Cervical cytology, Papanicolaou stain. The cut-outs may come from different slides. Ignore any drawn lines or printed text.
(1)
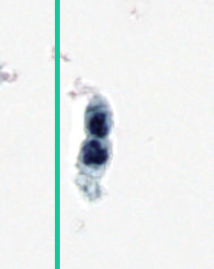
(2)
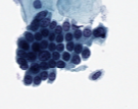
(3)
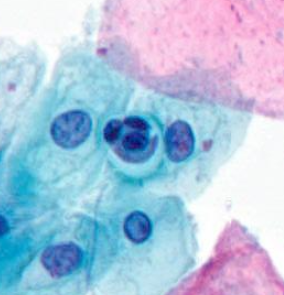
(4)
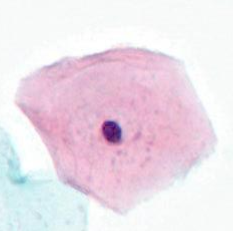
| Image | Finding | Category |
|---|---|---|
| 1 | polymorphonuclear neutrophil(s) | - |
| 2 | endocervical cell(s) | normal cellular component |
| 3 | ASC-US | epithelial cell abnormality, squamous |
| 4 | superficial squamous cell(s) | normal cellular component |